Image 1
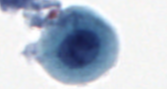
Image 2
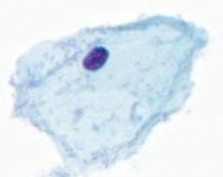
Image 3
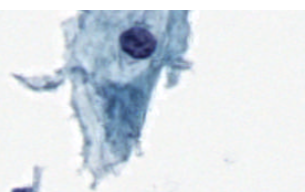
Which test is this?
Cervical cytology, Papanicolaou stain.
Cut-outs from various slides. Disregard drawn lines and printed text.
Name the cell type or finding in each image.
Image 1: squamous metaplasia
Image 2: intermediate squamous cell(s)
Image 3: intermediate squamous cell(s)